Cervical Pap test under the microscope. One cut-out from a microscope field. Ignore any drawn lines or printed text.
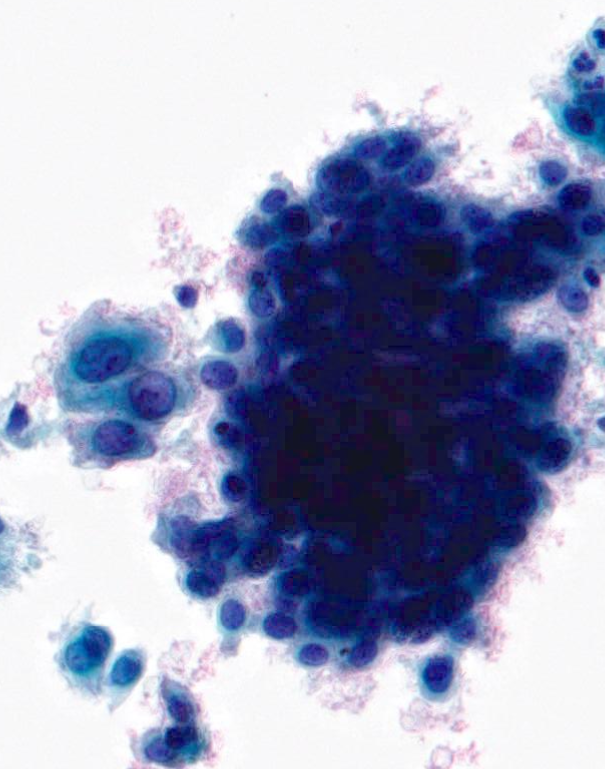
Interpretation: HSIL.